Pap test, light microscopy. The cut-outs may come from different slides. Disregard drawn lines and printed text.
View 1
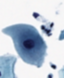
Finding: squamous metaplasia
Category: non-neoplastic finding
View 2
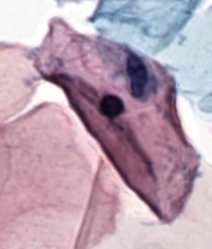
Finding: superficial squamous cell(s)
Category: normal cellular component
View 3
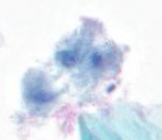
Finding: Trichomonas vaginalis
Category: organism
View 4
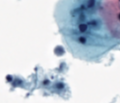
Finding: Trichomonas vaginalis
Category: organism
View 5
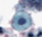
Finding: parabasal cell(s)
Category: normal cellular component
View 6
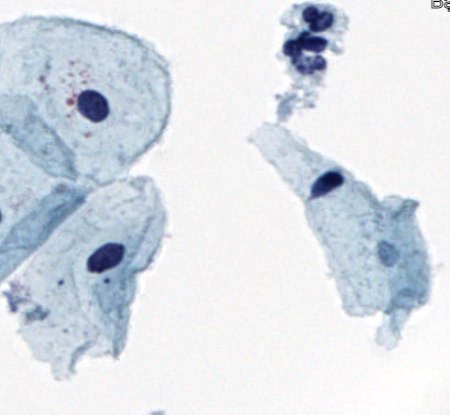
Finding: intermediate squamous cell(s)
Category: normal cellular component